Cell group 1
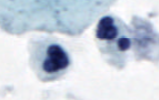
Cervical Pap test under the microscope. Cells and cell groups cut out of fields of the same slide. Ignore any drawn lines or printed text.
Interpretation: polymorphonuclear neutrophil(s).
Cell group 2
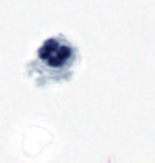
Polymorphonuclear neutrophil(s).
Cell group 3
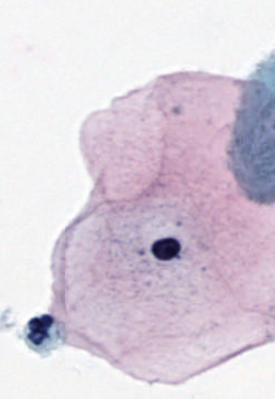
Interpretation: superficial squamous cell(s).
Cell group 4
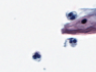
This shows polymorphonuclear neutrophil(s).
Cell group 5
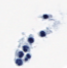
This shows polymorphonuclear neutrophil(s).